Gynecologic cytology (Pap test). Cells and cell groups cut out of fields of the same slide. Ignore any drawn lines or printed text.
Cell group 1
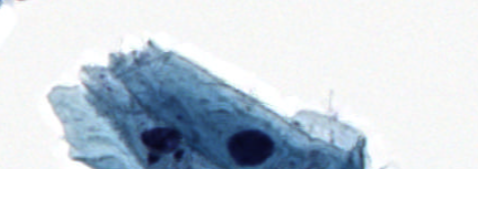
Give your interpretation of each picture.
This shows intermediate squamous cell(s).
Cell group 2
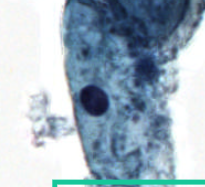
Seen here: intermediate squamous cell(s) (category: normal cellular component).
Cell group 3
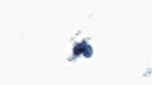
Read as parabasal cell(s).
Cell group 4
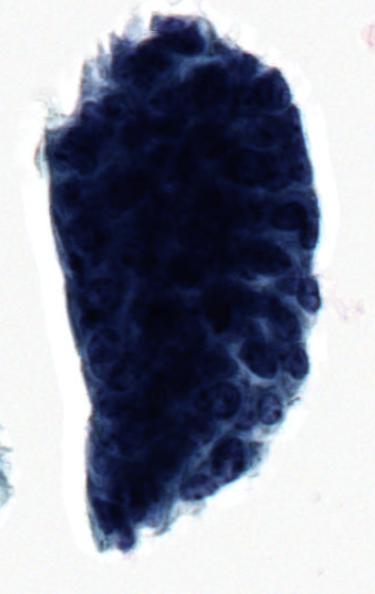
This shows atypical glandular cells, favor neoplastic (AGC-FN).
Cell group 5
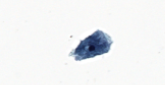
Squamous metaplasia.
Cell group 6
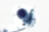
Read as endometrial cells.